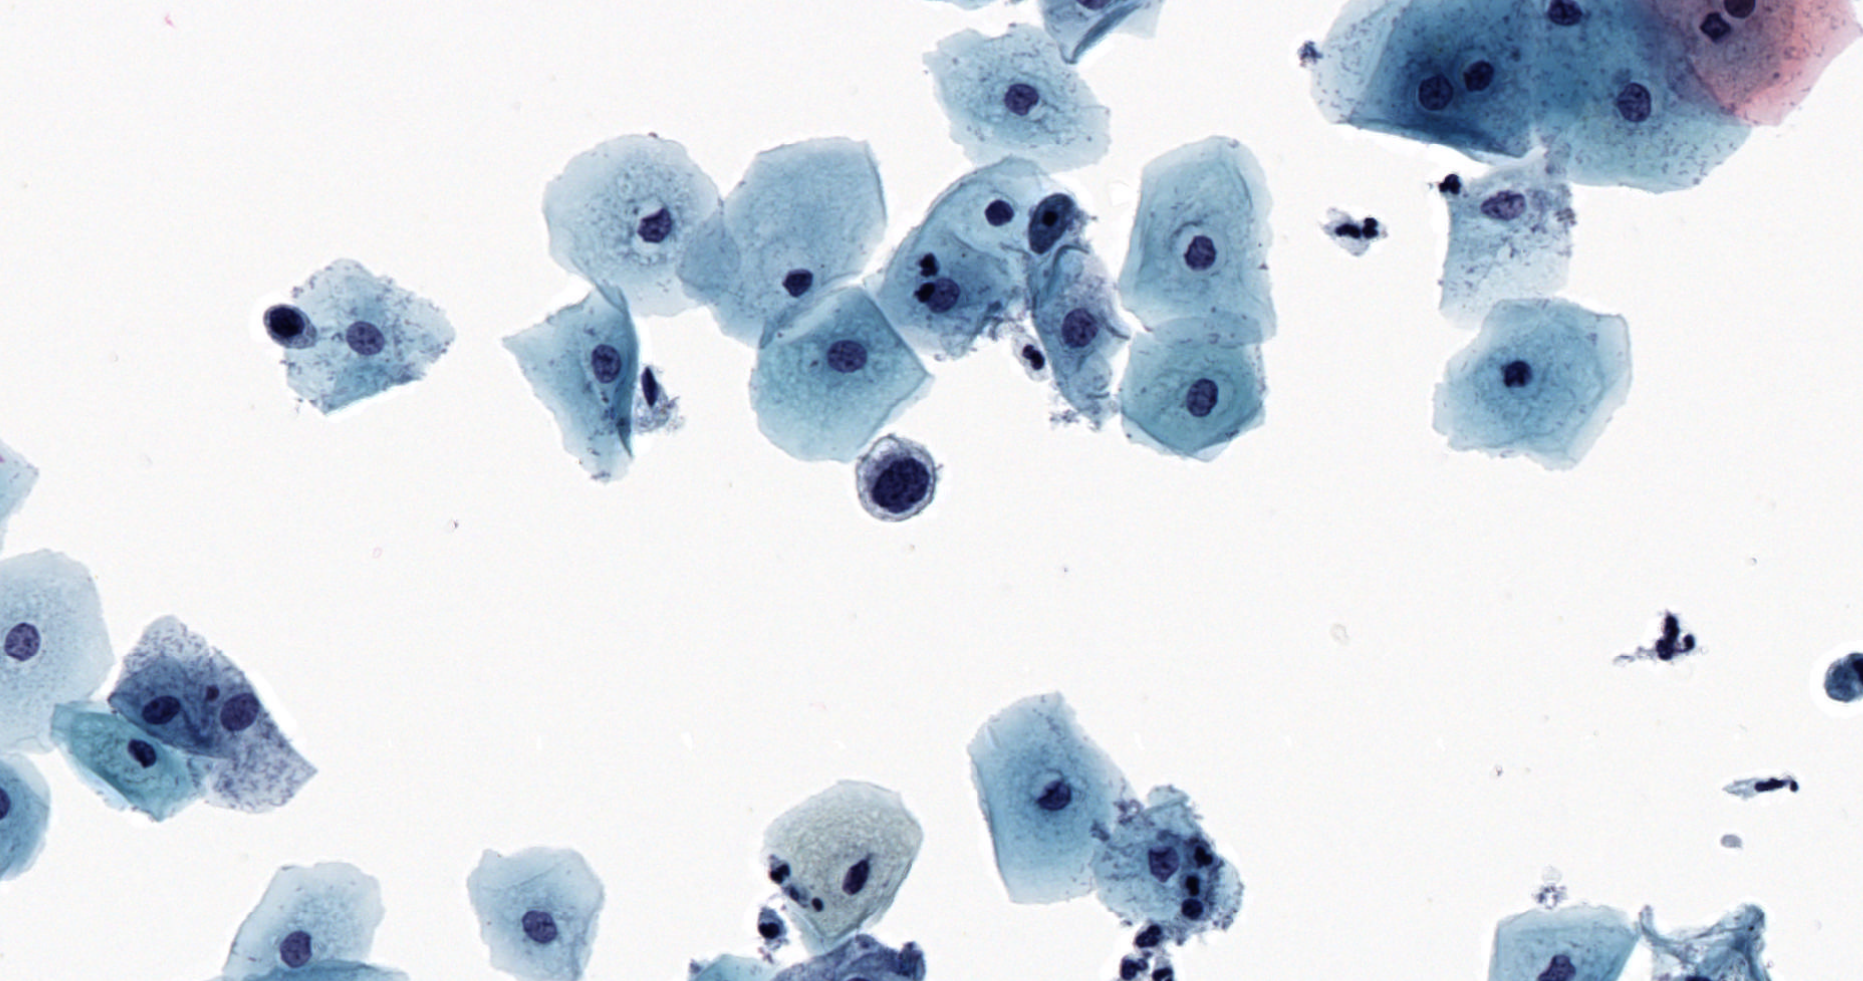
Cervical cytology, Papanicolaou stain.
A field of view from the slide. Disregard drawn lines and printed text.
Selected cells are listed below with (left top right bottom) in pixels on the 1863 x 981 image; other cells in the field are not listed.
HSIL at (234 279 329 376)
Superficial squamous cell(s) at (667 125 928 357)
Superficial squamous cell(s) at (746 758 940 955)
HSIL at (817 419 996 546)
HSIL at (838 409 970 544)
Superficial squamous cell(s) at (1393 288 1672 491)